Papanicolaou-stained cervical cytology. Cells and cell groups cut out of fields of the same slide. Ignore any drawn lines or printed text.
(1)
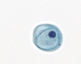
Finding: parabasal cell(s)
Category: normal cellular component
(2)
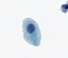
Finding: parabasal cell(s)
Category: normal cellular component
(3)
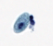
Finding: parabasal cell(s)
Category: normal cellular component
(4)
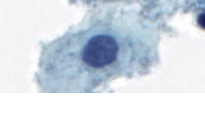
Finding: squamous cell(s) with repair
Category: non-neoplastic finding
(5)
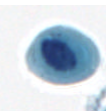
Finding: parabasal cell(s)
Category: normal cellular component
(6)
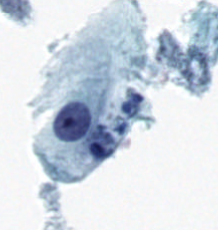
Finding: intermediate squamous cell(s)
Category: normal cellular component
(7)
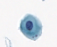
Finding: parabasal cell(s)
Category: normal cellular component
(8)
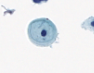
Finding: parabasal cell(s)
Category: normal cellular component